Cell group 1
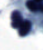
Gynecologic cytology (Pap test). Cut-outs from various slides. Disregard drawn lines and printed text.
Read as polymorphonuclear neutrophil(s).
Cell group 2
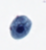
Seen here: squamous metaplasia (category: non-neoplastic finding).
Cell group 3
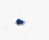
This shows polymorphonuclear neutrophil(s).